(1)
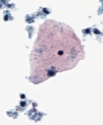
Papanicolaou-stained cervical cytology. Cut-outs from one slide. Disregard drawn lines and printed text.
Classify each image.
Superficial squamous cell(s).
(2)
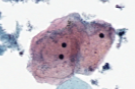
Superficial squamous cell(s). Category: normal cellular component.
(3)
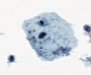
The finding here is intermediate squamous cell(s).
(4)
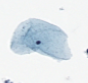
Intermediate squamous cell(s). Category: normal cellular component.
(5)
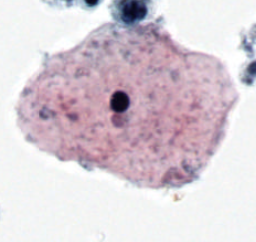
Superficial squamous cell(s).
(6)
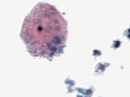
Interpretation: superficial squamous cell(s).